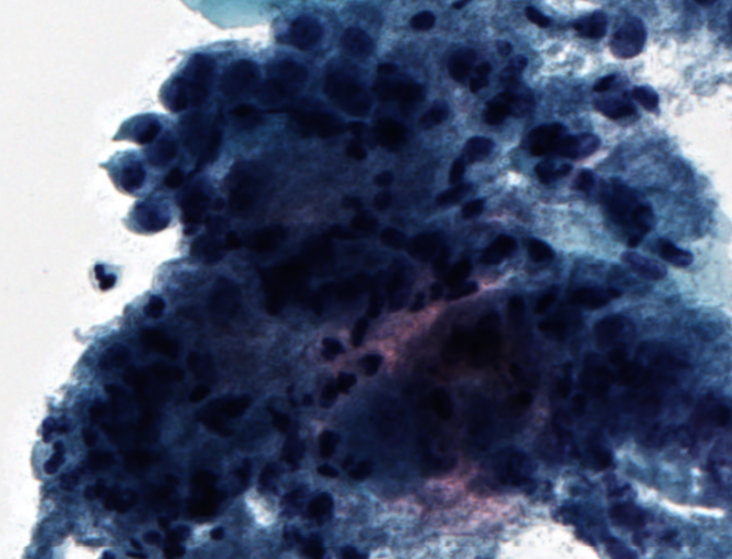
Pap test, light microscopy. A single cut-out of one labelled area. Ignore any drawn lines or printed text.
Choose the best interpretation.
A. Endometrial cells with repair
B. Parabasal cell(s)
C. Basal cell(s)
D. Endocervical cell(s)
D. Endocervical cell(s)